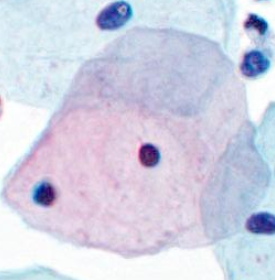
Gynecologic cytology (Pap test).
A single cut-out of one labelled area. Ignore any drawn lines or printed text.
{"finding": "superficial squamous cell(s)", "category": "normal cellular component"}